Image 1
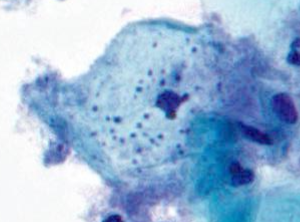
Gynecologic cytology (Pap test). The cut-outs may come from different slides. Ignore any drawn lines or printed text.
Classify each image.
Seen here: Gardnerella vaginalis (category: organism).
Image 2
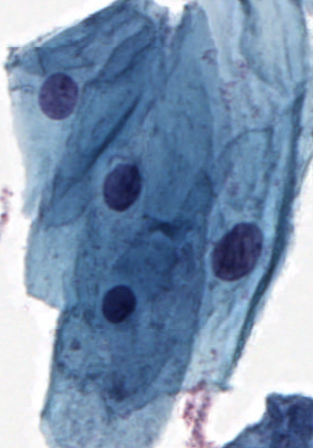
The finding here is intermediate squamous cell(s).